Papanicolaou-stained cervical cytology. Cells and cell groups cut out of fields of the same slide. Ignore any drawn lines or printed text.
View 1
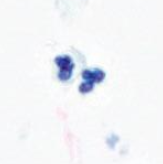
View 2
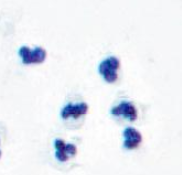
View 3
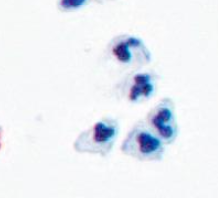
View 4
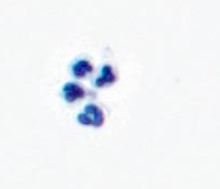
View 1: neutrophil(s)
View 2: neutrophil(s)
View 3: neutrophil(s)
View 4: neutrophil(s)